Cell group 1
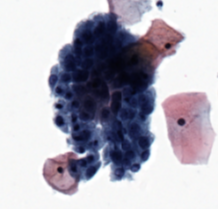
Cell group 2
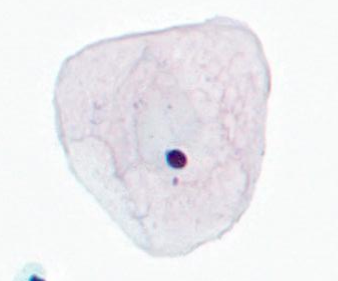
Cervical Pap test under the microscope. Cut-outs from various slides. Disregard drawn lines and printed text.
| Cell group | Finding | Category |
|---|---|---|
| 1 | endocervical glandular cell(s) | normal cellular component |
| 2 | superficial squamous cell(s) | normal cellular component |